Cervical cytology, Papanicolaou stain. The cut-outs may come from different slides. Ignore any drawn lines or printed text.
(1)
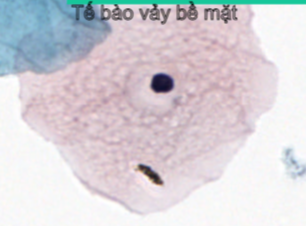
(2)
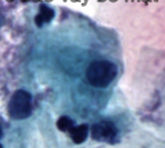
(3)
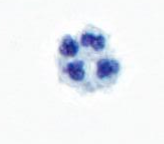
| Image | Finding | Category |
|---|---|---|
| 1 | superficial squamous cell(s) | normal cellular component |
| 2 | squamous metaplasia | non-neoplastic finding |
| 3 | polymorphonuclear neutrophil(s) | - |